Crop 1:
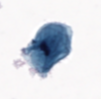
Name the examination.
Pap test, light microscopy.
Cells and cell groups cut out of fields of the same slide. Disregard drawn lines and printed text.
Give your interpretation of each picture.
The finding here is intermediate squamous cell(s).
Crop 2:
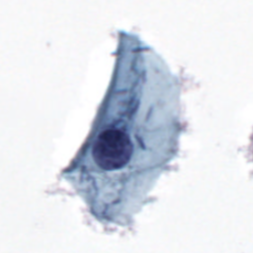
Interpretation: intermediate squamous cell(s).
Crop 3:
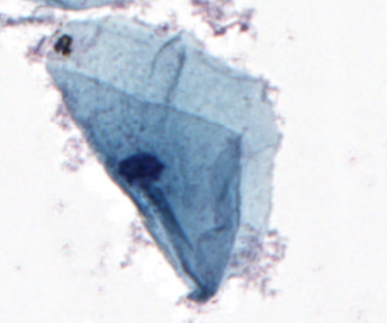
The finding here is intermediate squamous cell(s).
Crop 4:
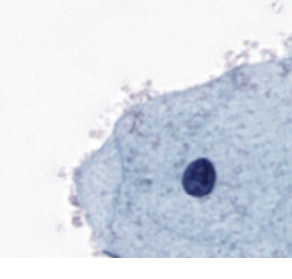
Intermediate squamous cell(s). Category: normal cellular component.
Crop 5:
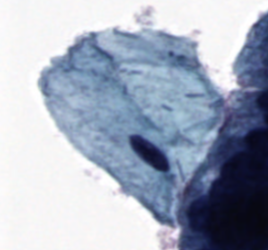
Intermediate squamous cell(s). Category: normal cellular component.
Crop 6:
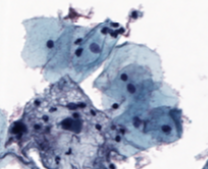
Intermediate squamous cell(s). Category: normal cellular component.